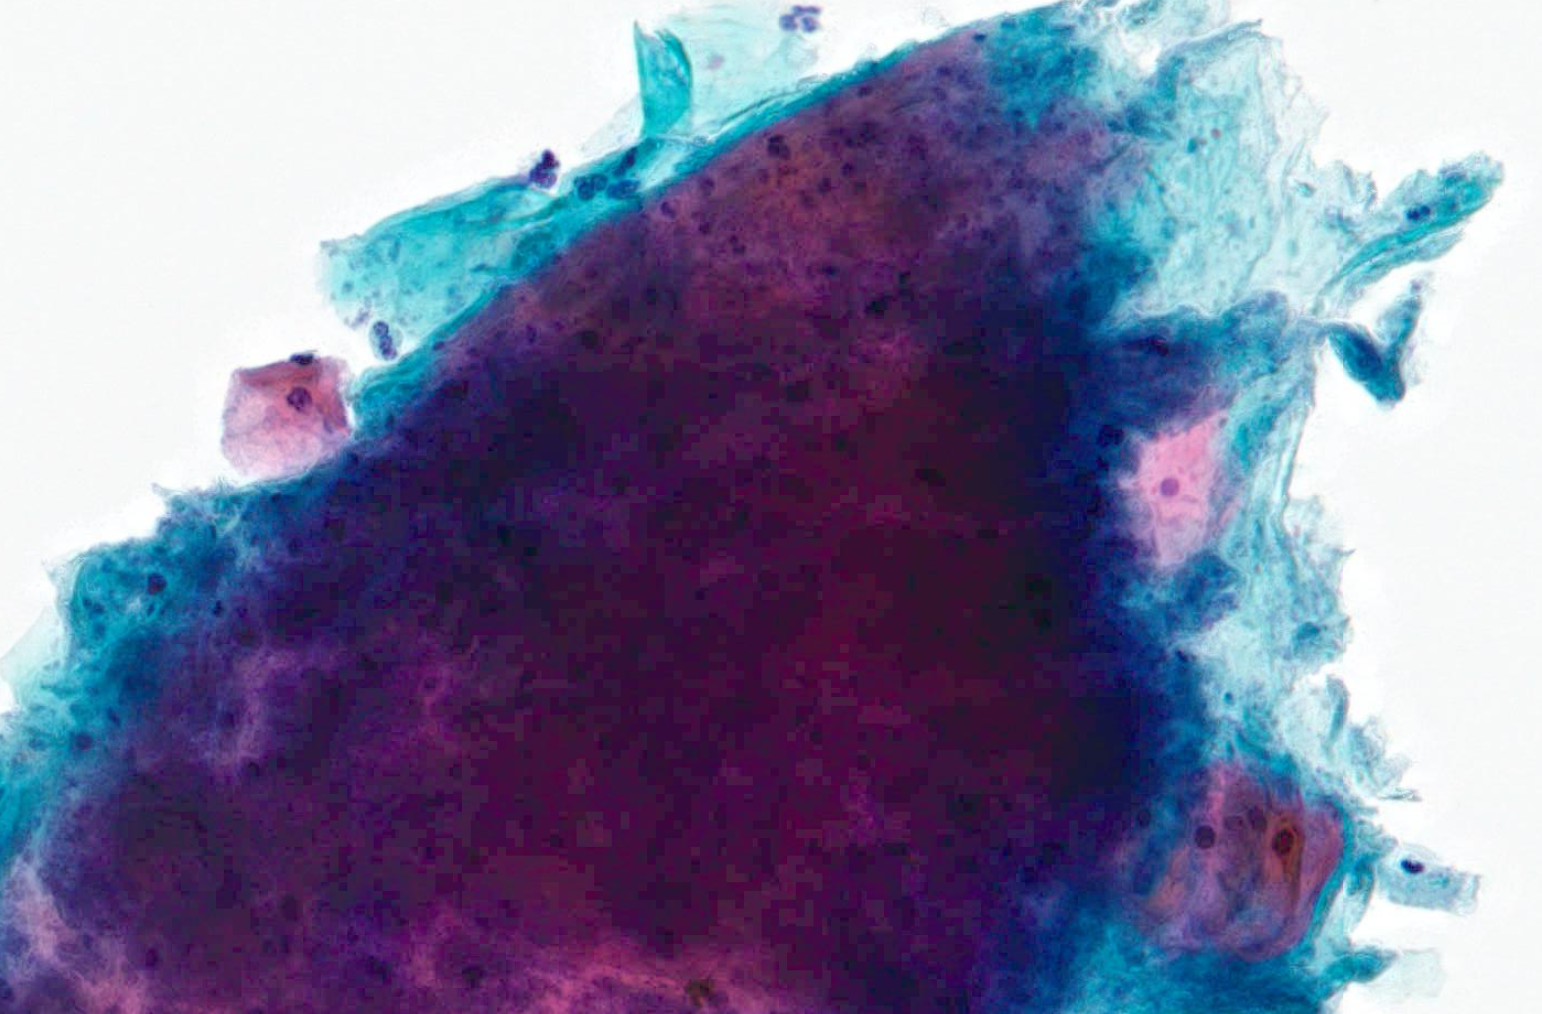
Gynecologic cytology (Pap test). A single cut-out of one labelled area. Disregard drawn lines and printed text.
Superficial squamous cell(s). Category: normal cellular component.